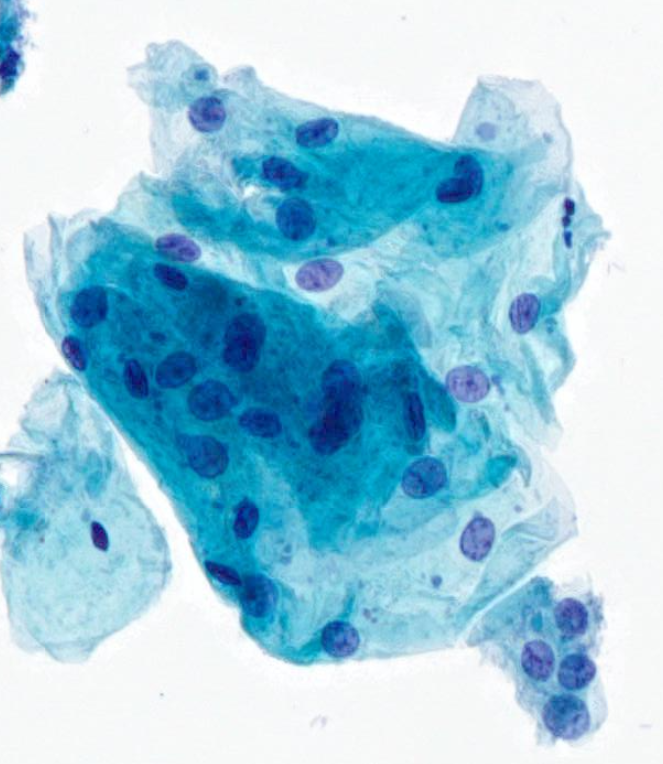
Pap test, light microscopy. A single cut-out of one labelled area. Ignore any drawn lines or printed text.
Intermediate squamous cell(s).